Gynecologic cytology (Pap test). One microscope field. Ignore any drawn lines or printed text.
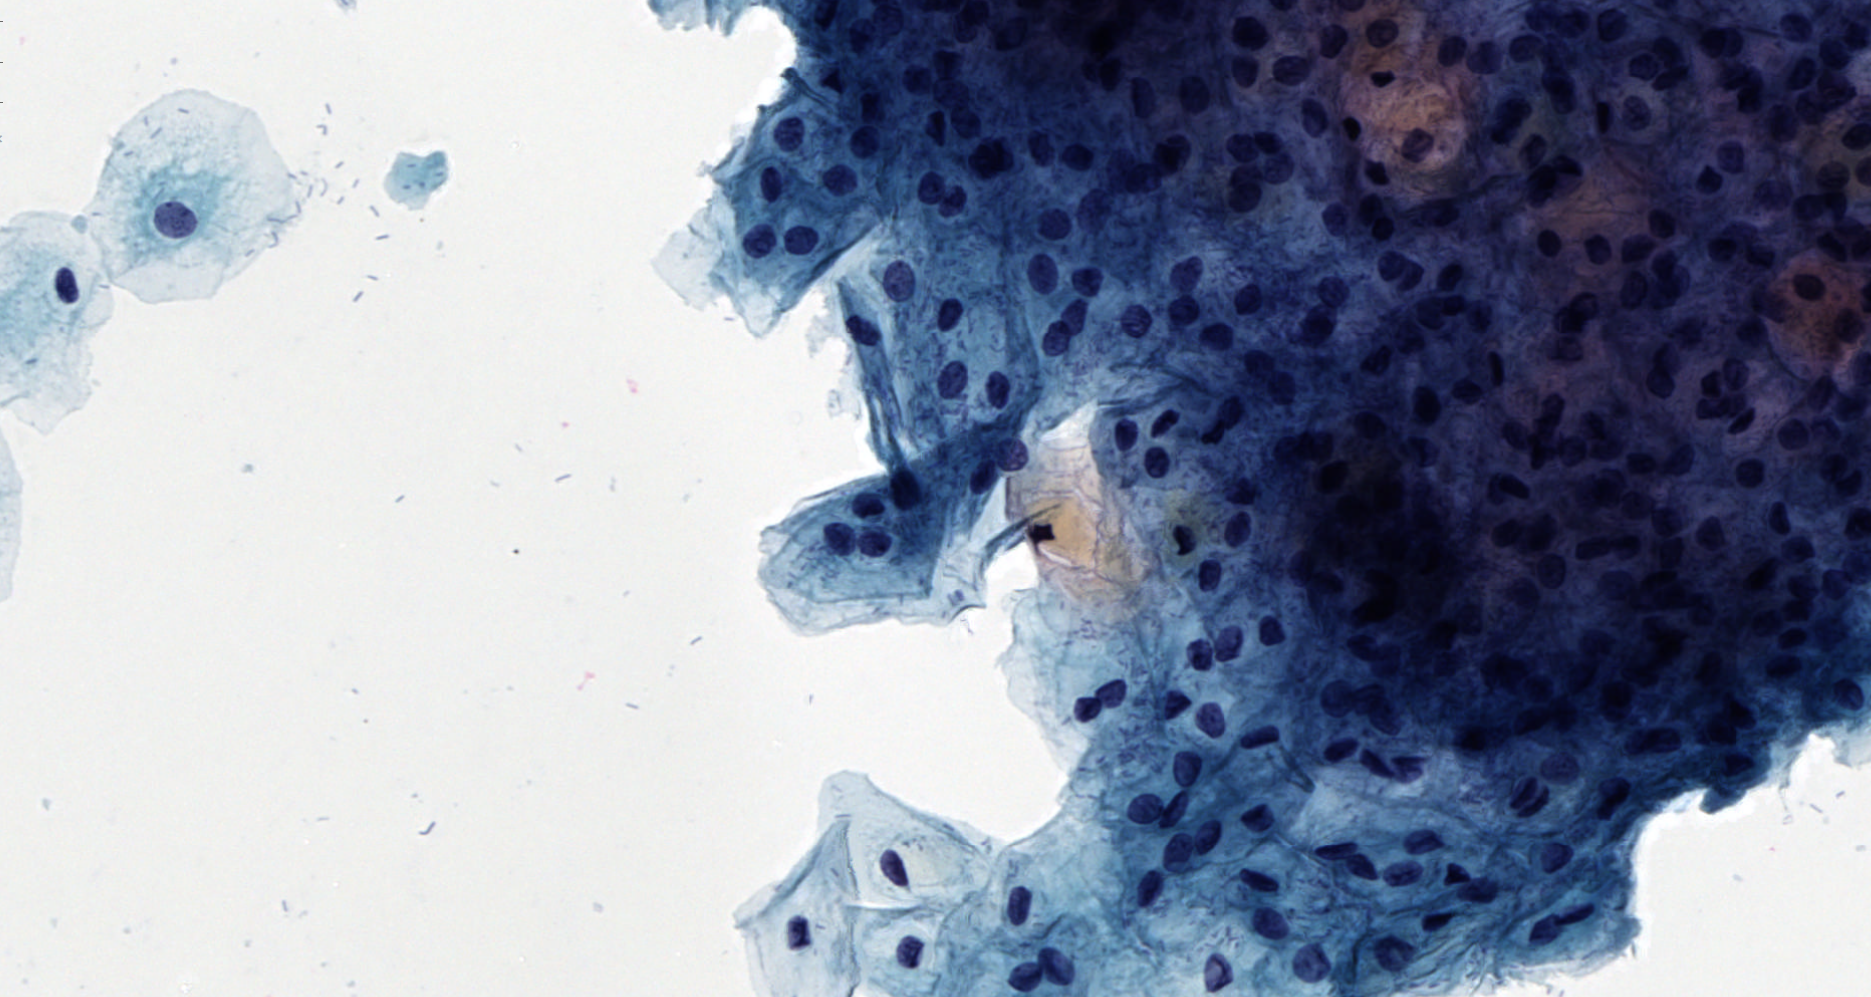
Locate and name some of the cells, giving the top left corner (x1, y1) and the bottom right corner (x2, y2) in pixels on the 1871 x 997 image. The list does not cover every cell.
1. Intermediate squamous cell(s): x1=73, y1=70, x2=318, y2=308